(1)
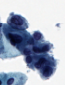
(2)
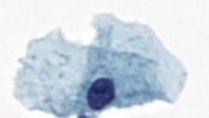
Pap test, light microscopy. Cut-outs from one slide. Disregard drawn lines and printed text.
Image 1: HSIL
Image 2: intermediate squamous cell(s)